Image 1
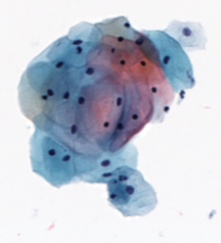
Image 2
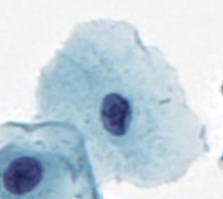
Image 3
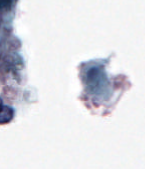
Gynecologic cytology (Pap test).
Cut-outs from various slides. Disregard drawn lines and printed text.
Image 1: superficial squamous cell(s)
Image 2: intermediate squamous cell(s)
Image 3: Trichomonas vaginalis